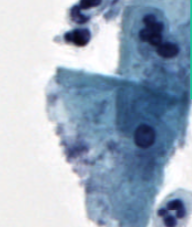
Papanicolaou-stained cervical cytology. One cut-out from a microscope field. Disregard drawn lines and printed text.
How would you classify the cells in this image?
Seen here: superficial squamous cell(s) (category: normal cellular component).